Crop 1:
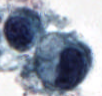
Cervical cytology, Papanicolaou stain.
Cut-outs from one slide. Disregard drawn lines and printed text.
Finding: atypical glandular cells, not otherwise specified (AGC-NOS)
Category: epithelial cell abnormality, glandular
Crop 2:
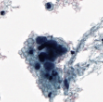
Finding: atypical glandular cells, not otherwise specified (AGC-NOS)
Category: epithelial cell abnormality, glandular
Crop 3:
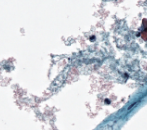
Finding: fungal organisms morphologically consistent with Candida spp.
Category: organism
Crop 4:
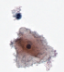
Finding: superficial squamous cell(s)
Category: normal cellular component
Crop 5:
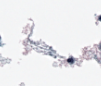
Finding: fungal organisms morphologically consistent with Candida spp.
Category: organism